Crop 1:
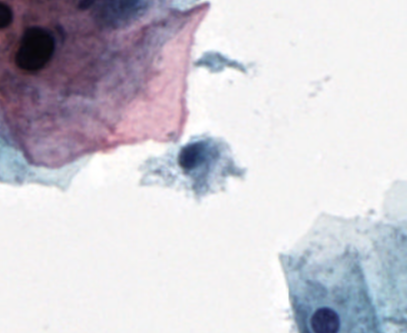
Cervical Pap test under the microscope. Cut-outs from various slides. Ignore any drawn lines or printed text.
The finding here is Trichomonas vaginalis.
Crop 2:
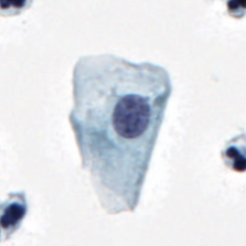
Interpretation: intermediate squamous cell(s).
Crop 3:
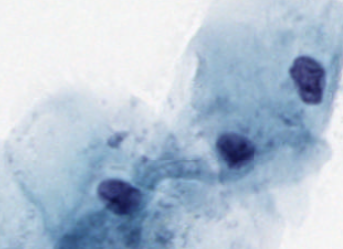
The finding here is intermediate squamous cell(s).